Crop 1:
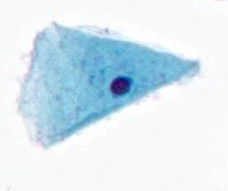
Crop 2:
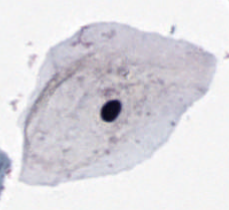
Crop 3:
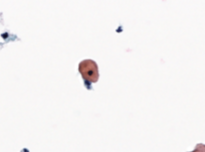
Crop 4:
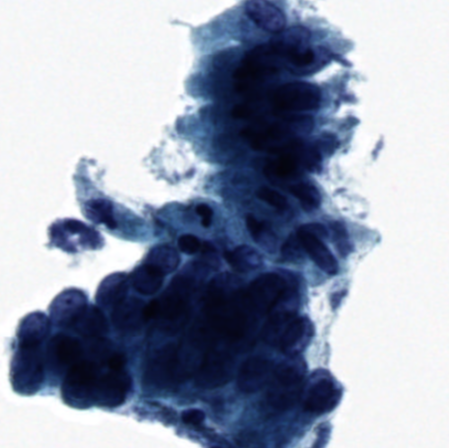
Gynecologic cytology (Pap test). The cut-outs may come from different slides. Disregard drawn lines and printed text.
Crop 1: superficial squamous cell(s)
Crop 2: superficial squamous cell(s)
Crop 3: keratotic change
Crop 4: endocervical cell(s)